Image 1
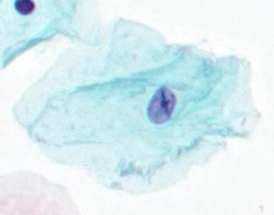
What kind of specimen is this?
Cervical Pap test under the microscope.
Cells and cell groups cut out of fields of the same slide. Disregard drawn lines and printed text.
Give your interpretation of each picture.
Seen here: intermediate squamous cell(s) (category: normal cellular component).
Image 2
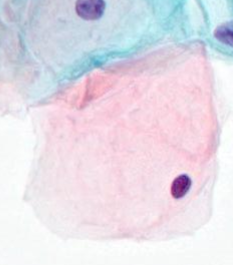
Seen here: superficial squamous cell(s) (category: normal cellular component).
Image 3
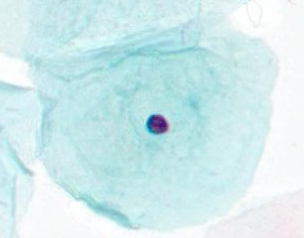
Superficial squamous cell(s).
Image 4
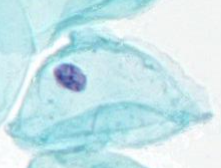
This shows intermediate squamous cell(s).
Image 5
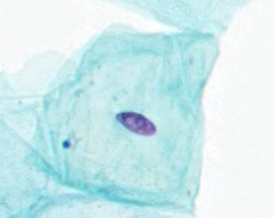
Intermediate squamous cell(s).
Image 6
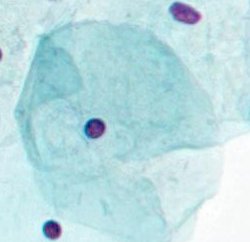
Read as superficial squamous cell(s).
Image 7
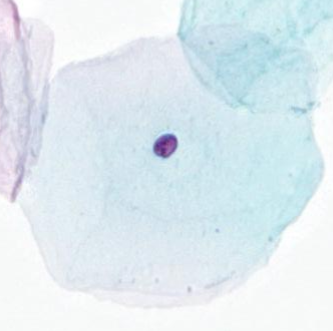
Read as superficial squamous cell(s).
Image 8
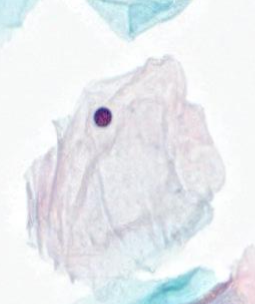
This shows superficial squamous cell(s).